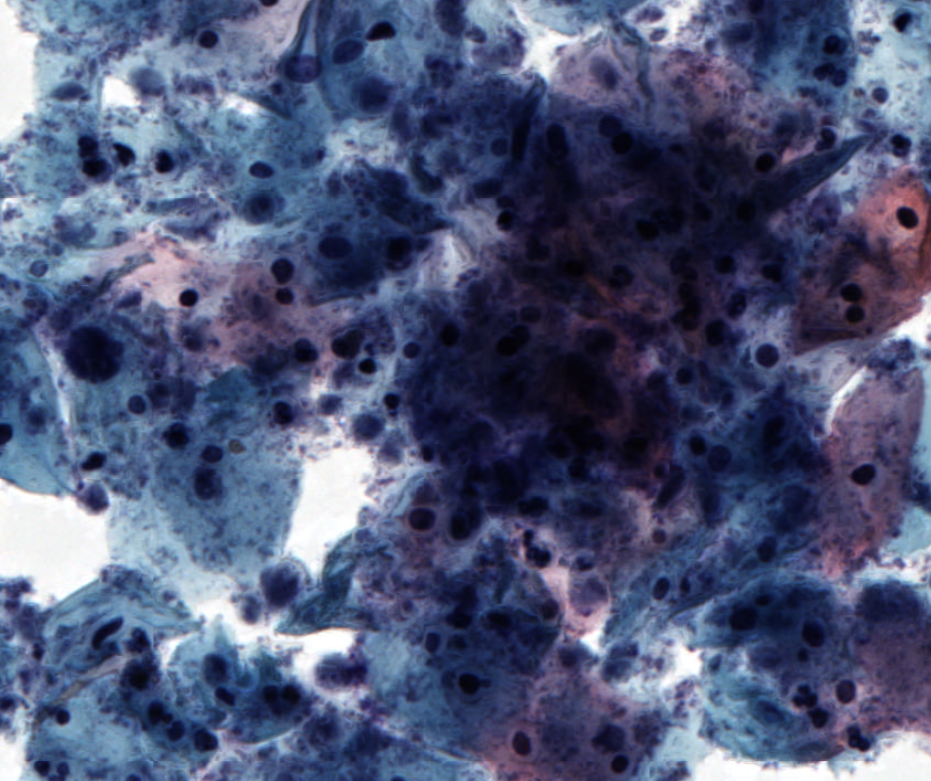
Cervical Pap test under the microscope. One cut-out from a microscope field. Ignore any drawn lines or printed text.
Shift in flora suggestive of bacterial vaginosis. Category: organism.